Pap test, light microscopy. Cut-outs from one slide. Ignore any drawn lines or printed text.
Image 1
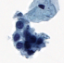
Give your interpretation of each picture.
Interpretation: ASC-H.
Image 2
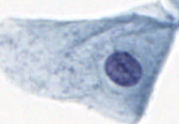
This shows intermediate squamous cell(s).
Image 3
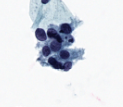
This shows HSIL.
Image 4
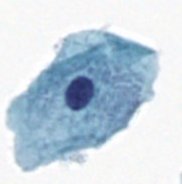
The finding here is intermediate squamous cell(s).
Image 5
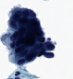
HSIL. Category: epithelial cell abnormality, squamous.